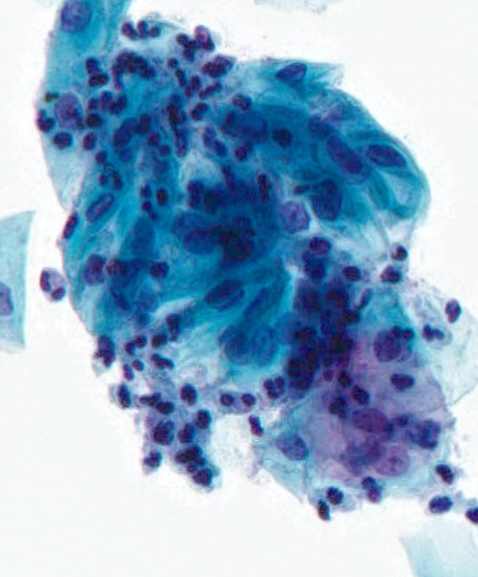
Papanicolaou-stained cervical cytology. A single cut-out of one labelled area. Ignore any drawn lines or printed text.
The finding here is intermediate squamous cell(s).